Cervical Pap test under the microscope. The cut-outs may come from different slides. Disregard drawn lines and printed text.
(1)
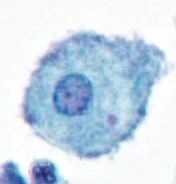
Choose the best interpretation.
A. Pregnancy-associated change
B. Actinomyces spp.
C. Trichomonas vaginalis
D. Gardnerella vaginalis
D. Gardnerella vaginalis
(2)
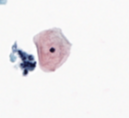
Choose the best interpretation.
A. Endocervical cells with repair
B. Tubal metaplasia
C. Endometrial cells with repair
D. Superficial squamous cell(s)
D. Superficial squamous cell(s)
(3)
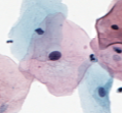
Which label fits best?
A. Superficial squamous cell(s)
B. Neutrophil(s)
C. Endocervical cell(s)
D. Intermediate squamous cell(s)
D. Intermediate squamous cell(s)